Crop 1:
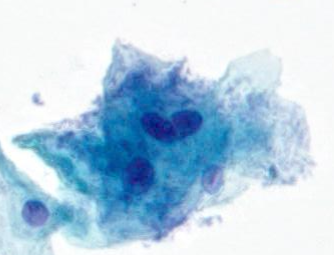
Cervical cytology, Papanicolaou stain.
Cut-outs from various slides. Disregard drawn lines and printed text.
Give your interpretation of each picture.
Read as shift in flora suggestive of bacterial vaginosis.
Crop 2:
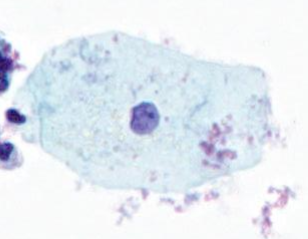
Intermediate squamous cell(s). Category: normal cellular component.
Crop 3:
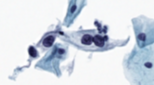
Interpretation: ASC-H.
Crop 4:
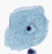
Seen here: superficial squamous cell(s) (category: normal cellular component).
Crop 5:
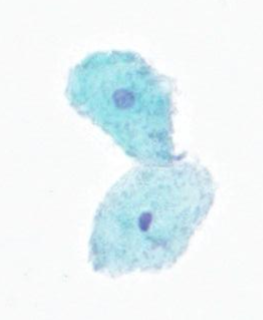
This shows superficial squamous cell(s).